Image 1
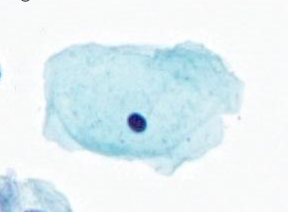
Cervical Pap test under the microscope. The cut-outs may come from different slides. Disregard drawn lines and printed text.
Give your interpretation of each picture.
Superficial squamous cell(s).
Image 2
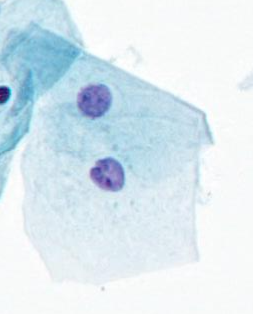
Intermediate squamous cell(s). Category: normal cellular component.
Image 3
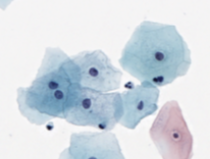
The finding here is intermediate squamous cell(s).